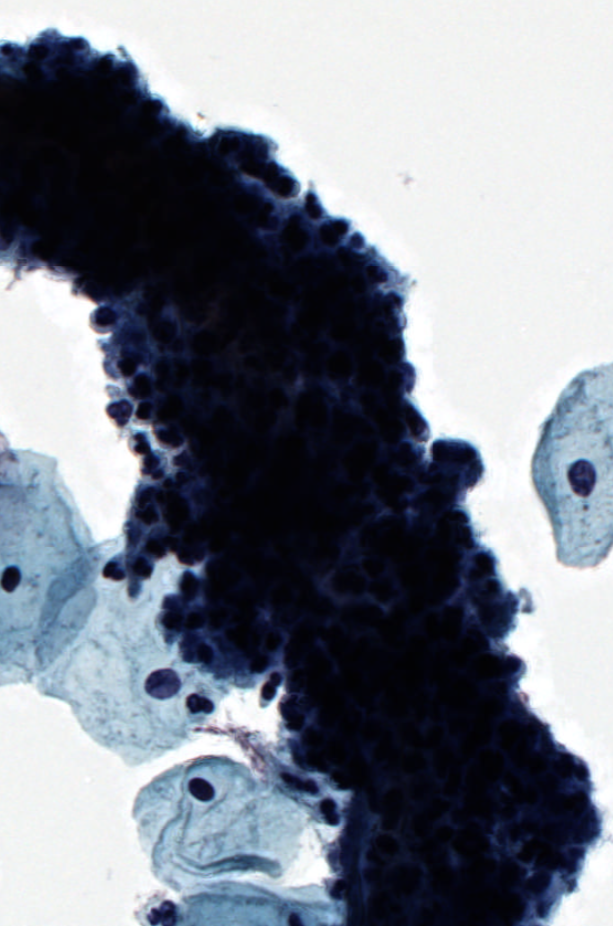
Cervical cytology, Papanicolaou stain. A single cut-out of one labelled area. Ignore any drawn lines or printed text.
Read as endometrial cells.